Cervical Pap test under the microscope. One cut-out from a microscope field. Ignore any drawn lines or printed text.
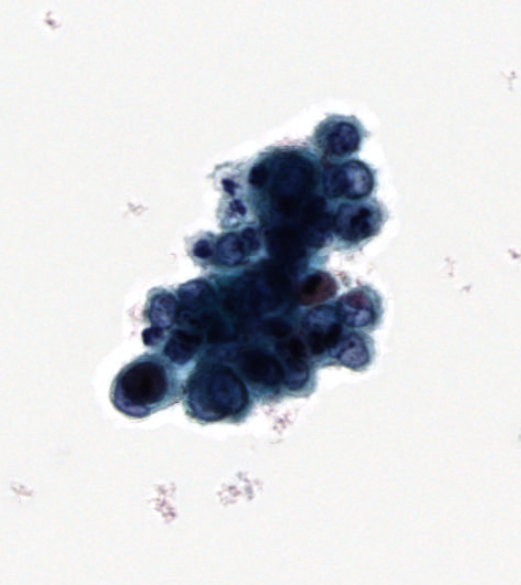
{"finding": "HSIL", "category": "epithelial cell abnormality, squamous"}